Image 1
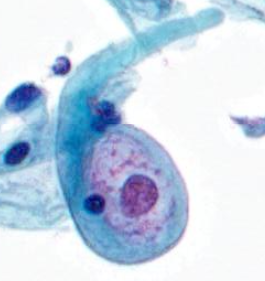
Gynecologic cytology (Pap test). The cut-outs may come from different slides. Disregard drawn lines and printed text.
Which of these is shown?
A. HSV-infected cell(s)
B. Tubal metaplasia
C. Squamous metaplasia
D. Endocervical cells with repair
C. Squamous metaplasia
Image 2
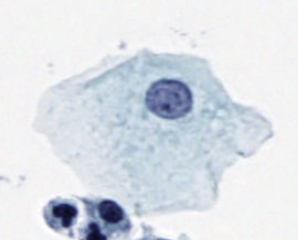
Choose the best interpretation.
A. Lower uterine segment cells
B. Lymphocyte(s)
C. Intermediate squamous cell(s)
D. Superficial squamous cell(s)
C. Intermediate squamous cell(s)